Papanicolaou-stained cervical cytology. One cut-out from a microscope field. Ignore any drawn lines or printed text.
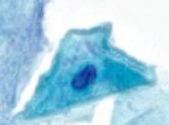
Read as intermediate squamous cell(s).